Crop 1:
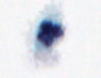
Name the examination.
Cervical cytology, Papanicolaou stain.
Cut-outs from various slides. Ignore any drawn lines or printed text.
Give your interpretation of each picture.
Neutrophil(s).
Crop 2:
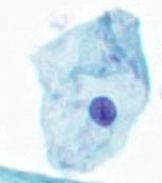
Interpretation: intermediate squamous cell(s).
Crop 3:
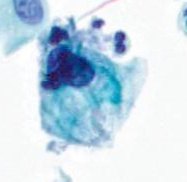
Low-grade squamous intraepithelial lesion (LSIL). Category: epithelial cell abnormality, squamous.
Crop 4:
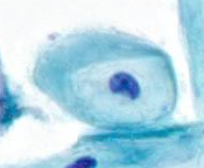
Intermediate squamous cell(s). Category: normal cellular component.
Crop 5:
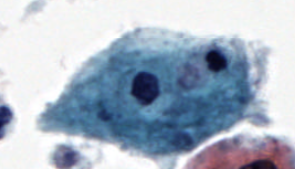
Seen here: superficial squamous cell(s) (category: normal cellular component).
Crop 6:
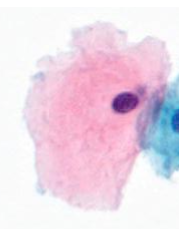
Read as superficial squamous cell(s).
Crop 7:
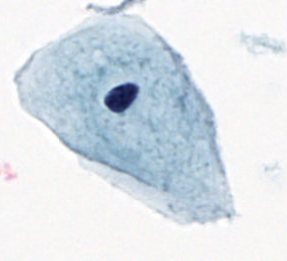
Seen here: intermediate squamous cell(s) (category: normal cellular component).
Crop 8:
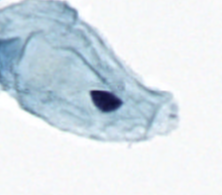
Superficial squamous cell(s).